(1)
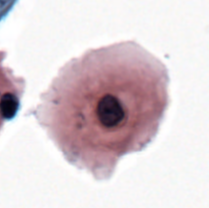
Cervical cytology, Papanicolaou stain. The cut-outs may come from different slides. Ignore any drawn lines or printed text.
The finding here is atypical squamous cells of undetermined significance (ASC-US).
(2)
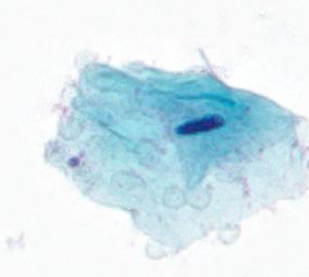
This shows superficial squamous cell(s).
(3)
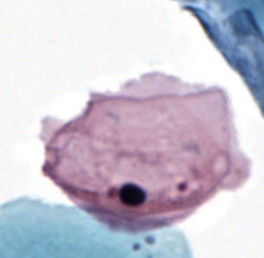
The finding here is superficial squamous cell(s).
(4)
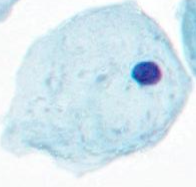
Intermediate squamous cell(s).
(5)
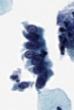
Endocervical cell(s). Category: normal cellular component.